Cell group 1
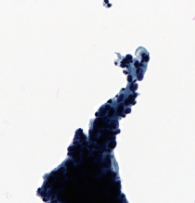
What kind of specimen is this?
Papanicolaou-stained cervical cytology.
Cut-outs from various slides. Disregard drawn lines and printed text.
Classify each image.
Read as ASC-H.
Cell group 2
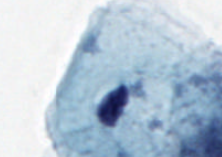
Superficial squamous cell(s).
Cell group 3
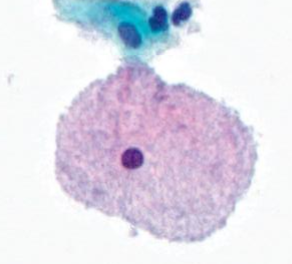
This shows shift in flora suggestive of bacterial vaginosis.
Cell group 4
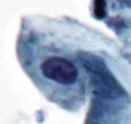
Intermediate squamous cell(s).
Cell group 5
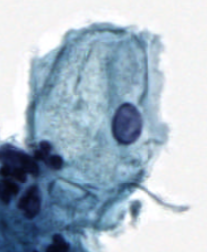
The finding here is intermediate squamous cell(s).
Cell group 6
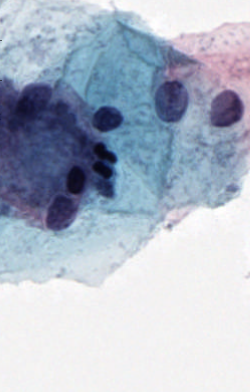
Intermediate squamous cell(s).
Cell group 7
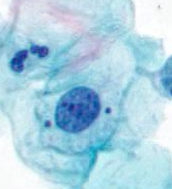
Seen here: atypical squamous cells of undetermined significance (ASC-US) (category: epithelial cell abnormality, squamous).
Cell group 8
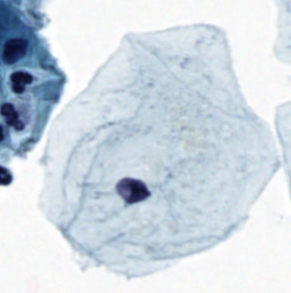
Intermediate squamous cell(s). Category: normal cellular component.